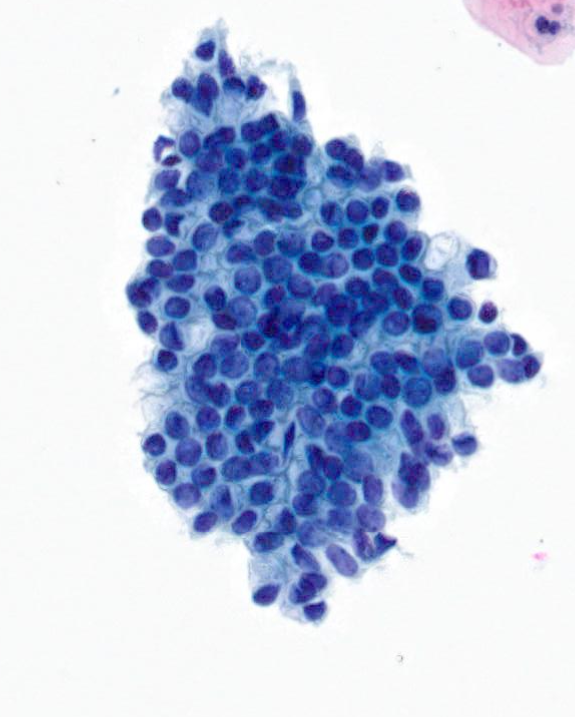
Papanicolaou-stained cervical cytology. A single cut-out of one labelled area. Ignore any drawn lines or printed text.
{"finding": "endocervical cell(s)", "category": "normal cellular component"}